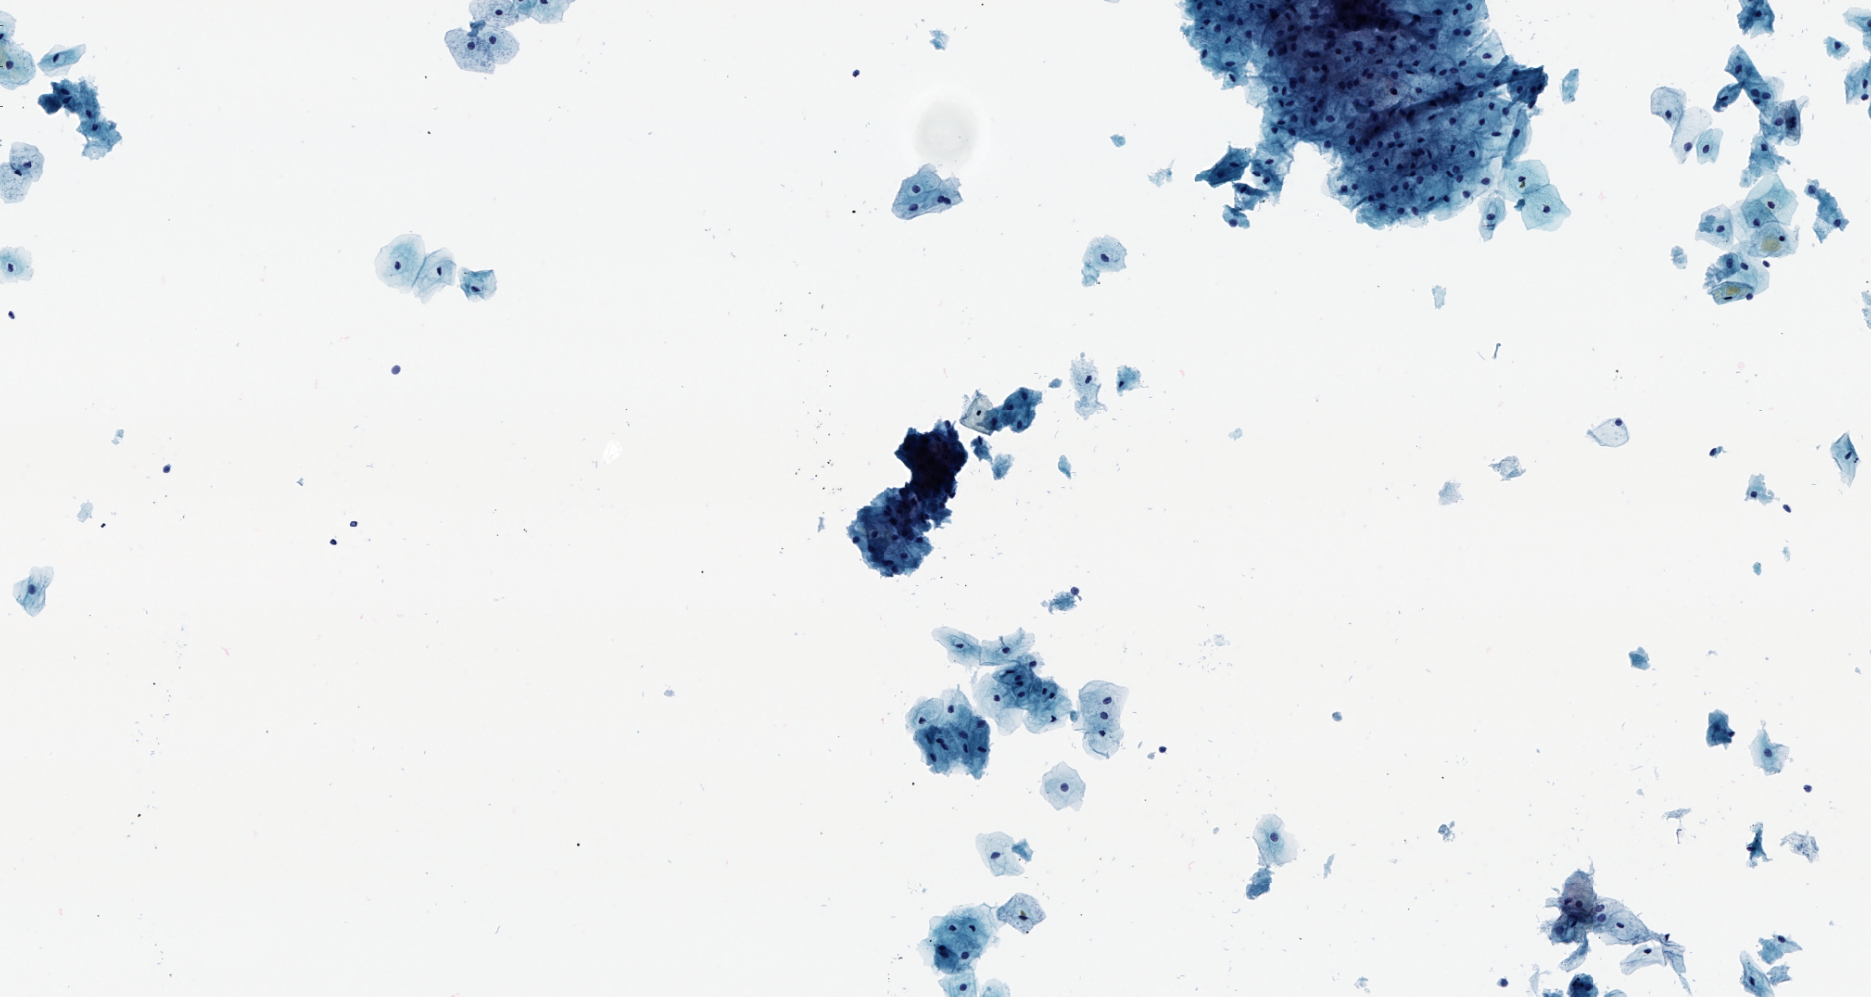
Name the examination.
Papanicolaou-stained cervical cytology.
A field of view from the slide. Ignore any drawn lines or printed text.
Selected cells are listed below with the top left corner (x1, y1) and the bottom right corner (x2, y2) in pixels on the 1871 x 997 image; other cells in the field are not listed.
Superficial squamous cell(s) at x1=356, y1=210, x2=554, y2=338
Intermediate squamous cell(s) at x1=1023, y1=745, x2=1121, y2=825
Superficial squamous cell(s) at x1=1492, y1=158, x2=1587, y2=235